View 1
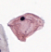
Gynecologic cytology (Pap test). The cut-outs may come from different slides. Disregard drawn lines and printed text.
Interpretation: superficial squamous cell(s).
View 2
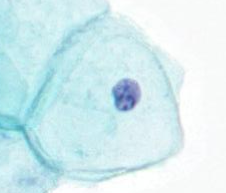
Intermediate squamous cell(s).
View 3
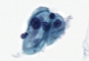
Read as low-grade squamous intraepithelial lesion (LSIL).
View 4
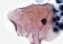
Read as superficial squamous cell(s).
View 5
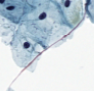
This shows Candida spp.
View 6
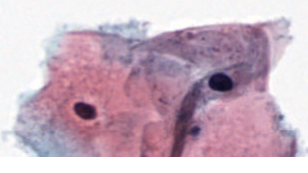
The finding here is superficial squamous cell(s).
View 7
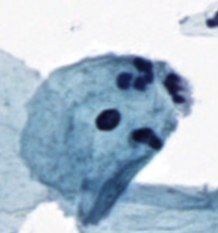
The finding here is superficial squamous cell(s).
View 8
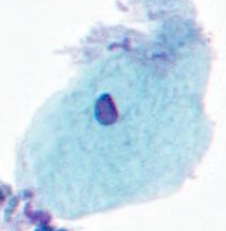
This shows superficial squamous cell(s).